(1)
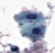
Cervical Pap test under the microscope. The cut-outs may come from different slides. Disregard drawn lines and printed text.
Read as squamous metaplasia.
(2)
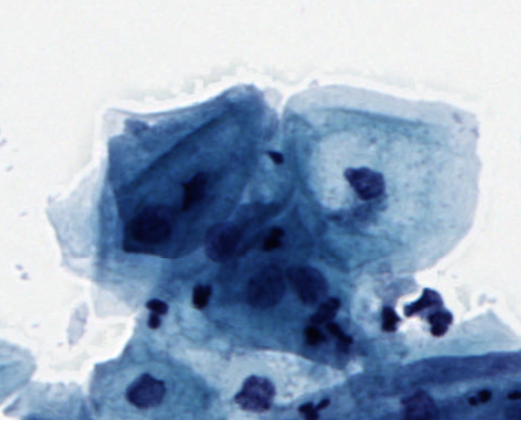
Intermediate squamous cell(s). Category: normal cellular component.
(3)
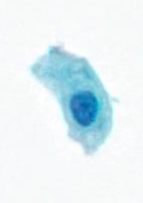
Seen here: squamous metaplasia (category: non-neoplastic finding).
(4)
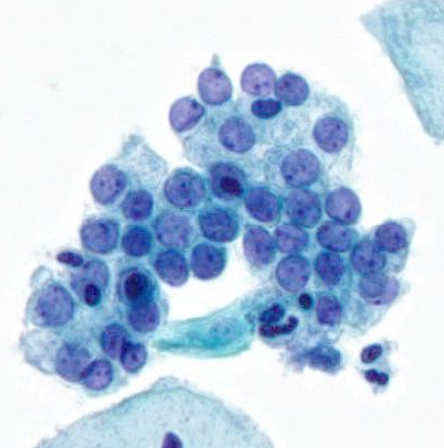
Read as endocervical cell(s).
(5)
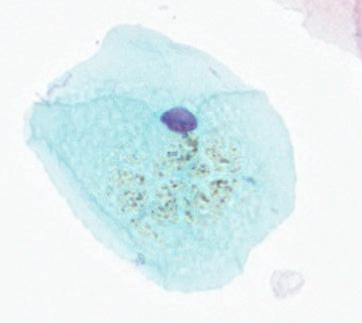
Intermediate squamous cell(s).
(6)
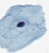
Read as intermediate squamous cell(s).
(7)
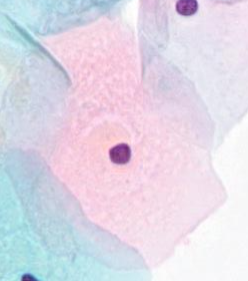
Seen here: superficial squamous cell(s) (category: normal cellular component).
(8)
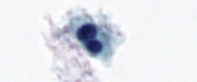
This shows neutrophil(s).